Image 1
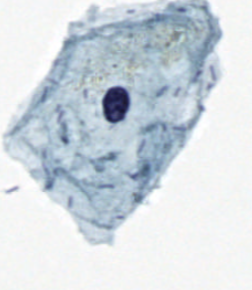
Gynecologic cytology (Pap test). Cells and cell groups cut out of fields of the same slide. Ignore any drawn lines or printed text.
Interpretation: intermediate squamous cell(s).
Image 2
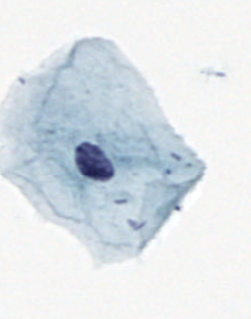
This shows intermediate squamous cell(s).